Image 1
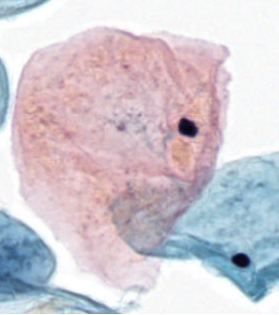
Gynecologic cytology (Pap test).
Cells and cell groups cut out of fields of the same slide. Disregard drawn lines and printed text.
Interpretation: superficial squamous cell(s).
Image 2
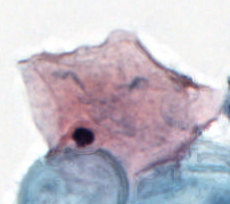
The finding here is superficial squamous cell(s).
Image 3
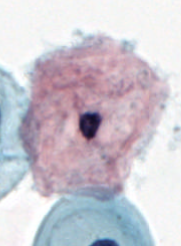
Superficial squamous cell(s). Category: normal cellular component.
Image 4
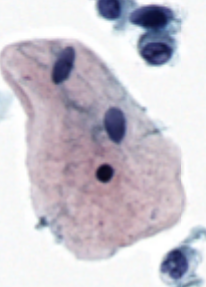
Seen here: superficial squamous cell(s) (category: normal cellular component).
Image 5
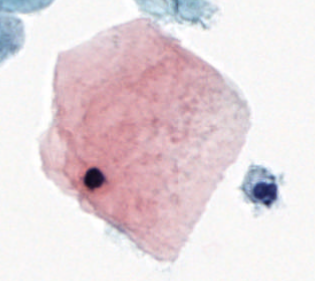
Read as superficial squamous cell(s).